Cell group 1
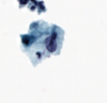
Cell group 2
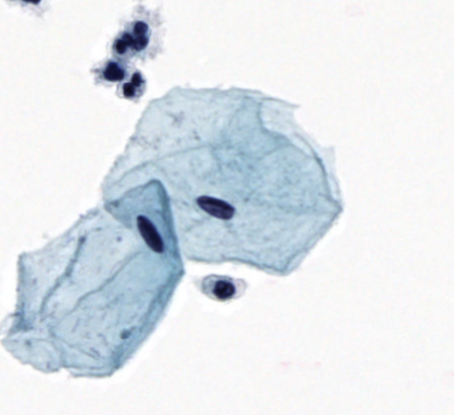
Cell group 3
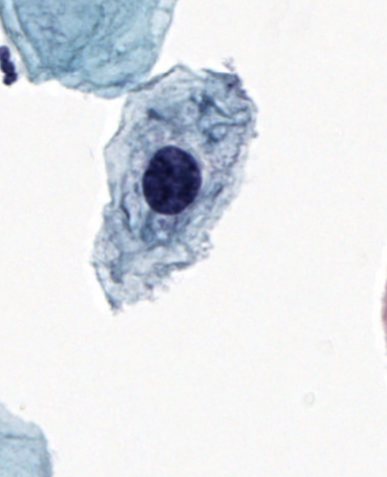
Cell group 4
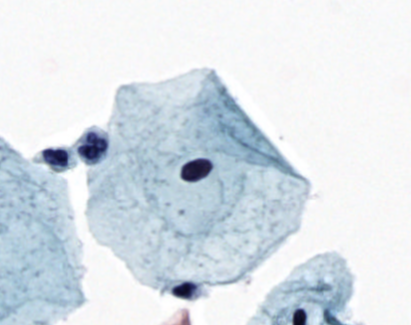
Cervical cytology, Papanicolaou stain.
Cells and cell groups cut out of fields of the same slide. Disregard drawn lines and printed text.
{"cell_group_1": "LSIL", "cell_group_2": "intermediate squamous cell(s)", "cell_group_3": "LSIL", "cell_group_4": "superficial squamous cell(s)"}